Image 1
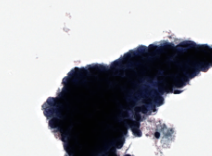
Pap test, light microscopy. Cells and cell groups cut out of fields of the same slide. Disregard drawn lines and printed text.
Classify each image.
Read as HSIL.
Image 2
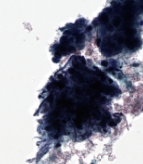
HSIL. Category: epithelial cell abnormality, squamous.
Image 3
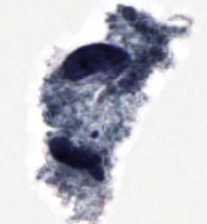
The finding here is HSIL.
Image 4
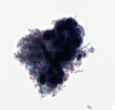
Seen here: HSIL (category: epithelial cell abnormality, squamous).
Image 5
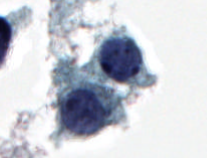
The finding here is HSIL.
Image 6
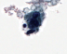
Read as HSIL.
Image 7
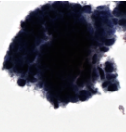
HSIL. Category: epithelial cell abnormality, squamous.
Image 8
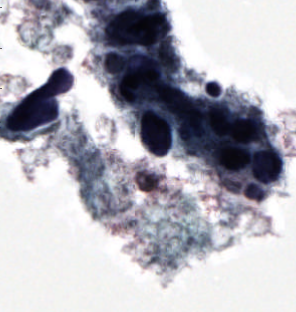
This shows HSIL.